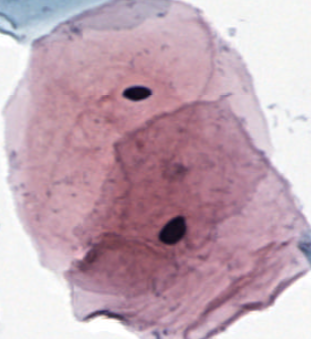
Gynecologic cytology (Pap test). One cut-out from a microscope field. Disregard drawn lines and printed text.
Superficial squamous cell(s).